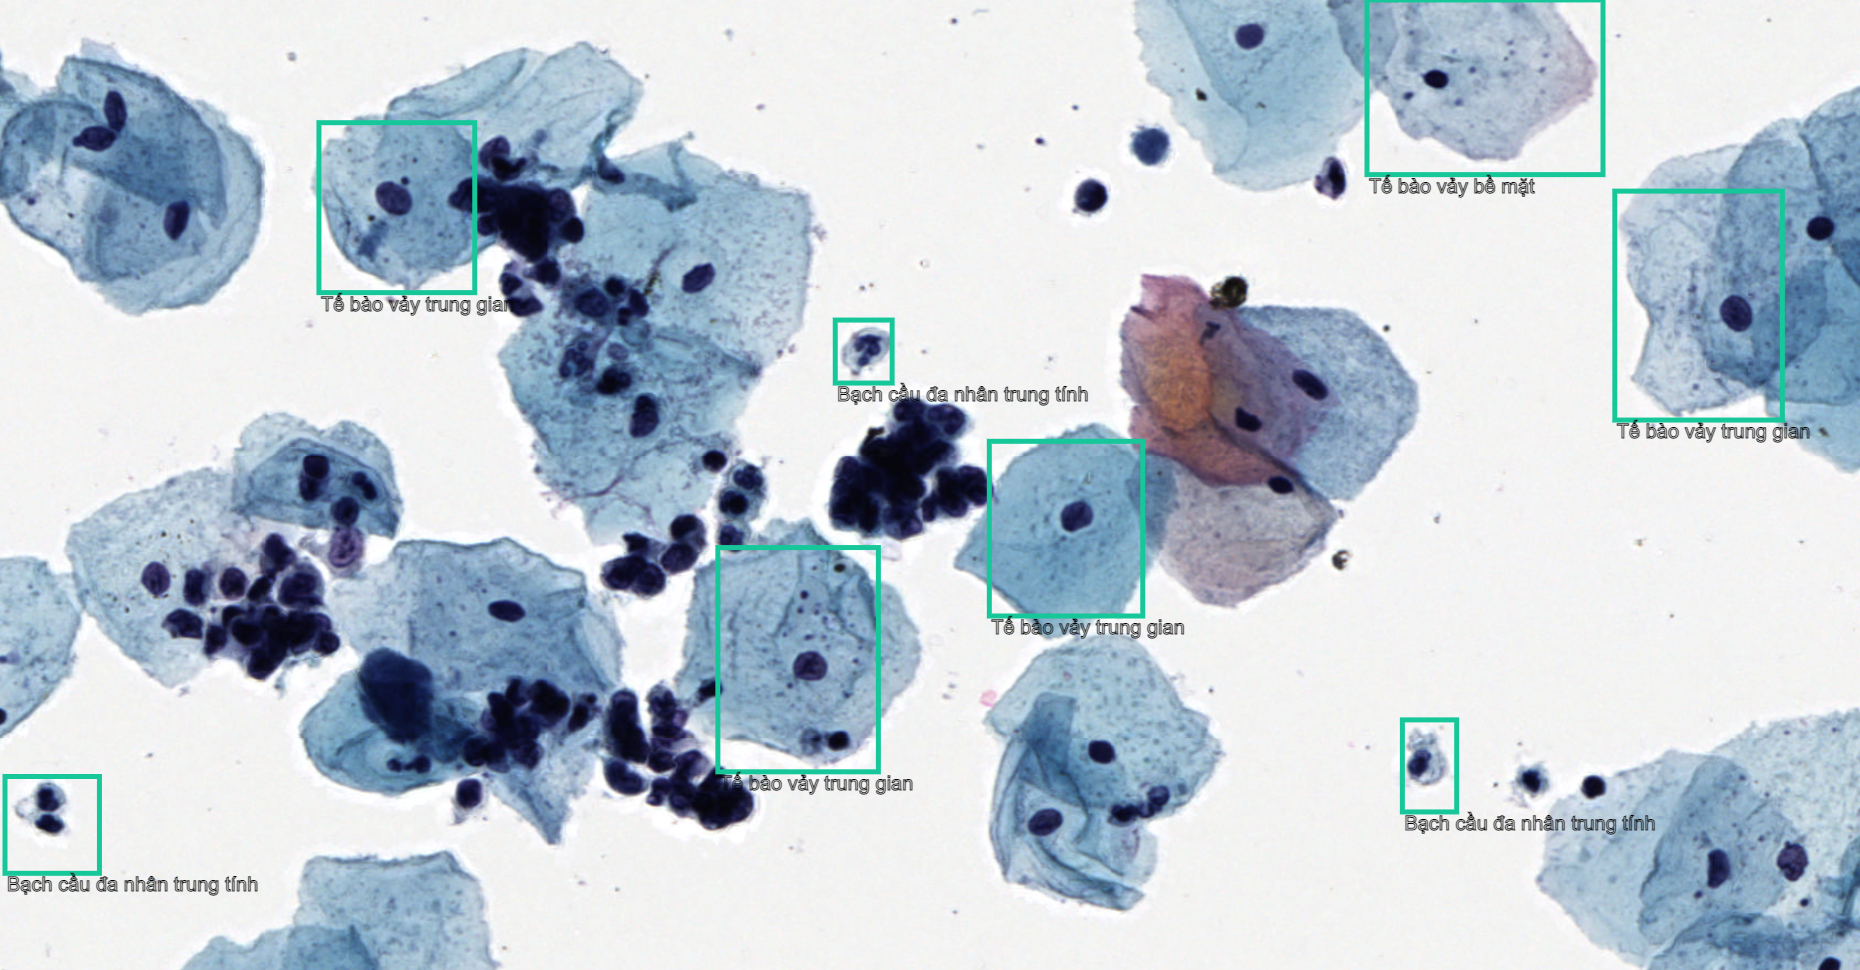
Cervical Pap test under the microscope.
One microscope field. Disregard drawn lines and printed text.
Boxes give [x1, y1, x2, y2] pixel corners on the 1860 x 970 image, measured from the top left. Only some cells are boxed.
Polymorphonuclear neutrophil(s) at [5, 777, 99, 873]
Intermediate squamous cell(s) at [319, 123, 475, 293]
Intermediate squamous cell(s) at [718, 548, 878, 772]
Polymorphonuclear neutrophil(s) at [835, 320, 892, 383]
Intermediate squamous cell(s) at [989, 441, 1143, 616]
Superficial squamous cell(s) at [1367, 0, 1603, 175]
Polymorphonuclear neutrophil(s) at [1402, 720, 1457, 812]
Intermediate squamous cell(s) at [1615, 191, 1782, 420]